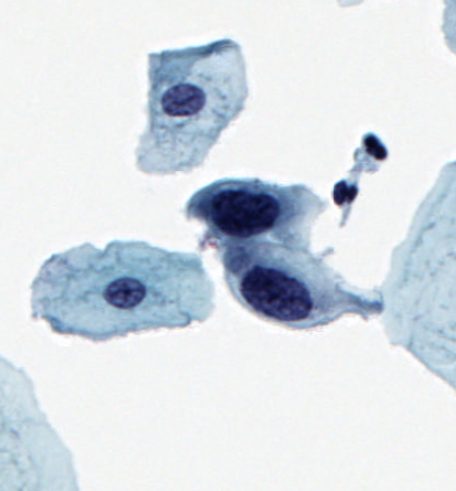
Pap test, light microscopy.
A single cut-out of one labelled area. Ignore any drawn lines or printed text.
Read as atypical squamous cells, cannot exclude HSIL (ASC-H).